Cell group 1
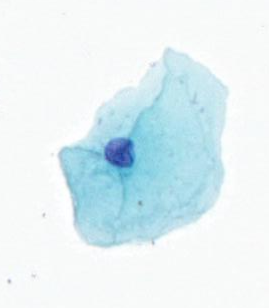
Pap test, light microscopy.
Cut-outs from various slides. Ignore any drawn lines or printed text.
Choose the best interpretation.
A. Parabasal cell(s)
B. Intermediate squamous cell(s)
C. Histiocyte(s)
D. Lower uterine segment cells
B. Intermediate squamous cell(s)
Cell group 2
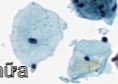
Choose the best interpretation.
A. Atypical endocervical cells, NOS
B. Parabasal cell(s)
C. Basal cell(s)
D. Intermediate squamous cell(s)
D. Intermediate squamous cell(s)
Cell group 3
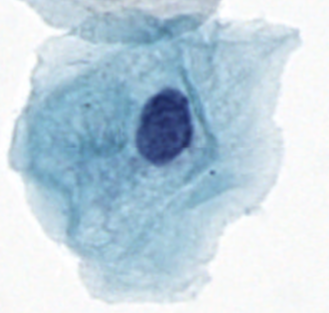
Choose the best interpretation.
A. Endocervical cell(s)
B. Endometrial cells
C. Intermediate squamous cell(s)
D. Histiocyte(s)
C. Intermediate squamous cell(s)